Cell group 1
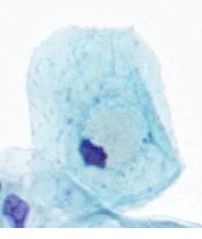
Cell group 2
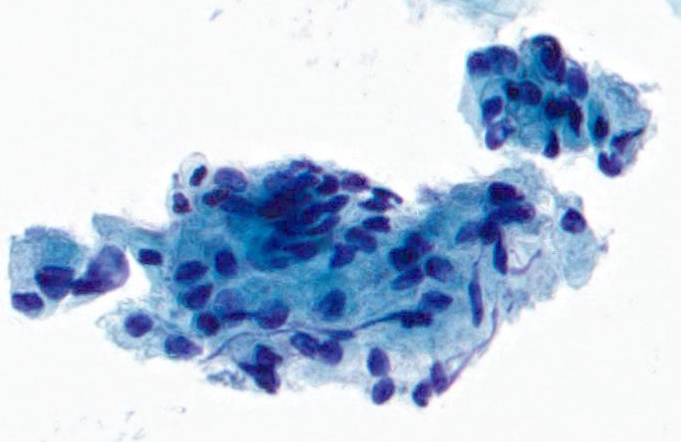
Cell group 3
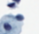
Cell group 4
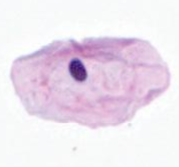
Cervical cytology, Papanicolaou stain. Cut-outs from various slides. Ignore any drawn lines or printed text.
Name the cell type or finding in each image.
Cell group 1: intermediate squamous cell(s)
Cell group 2: endocervical glandular cell(s)
Cell group 3: Trichomonas vaginalis
Cell group 4: superficial squamous cell(s)